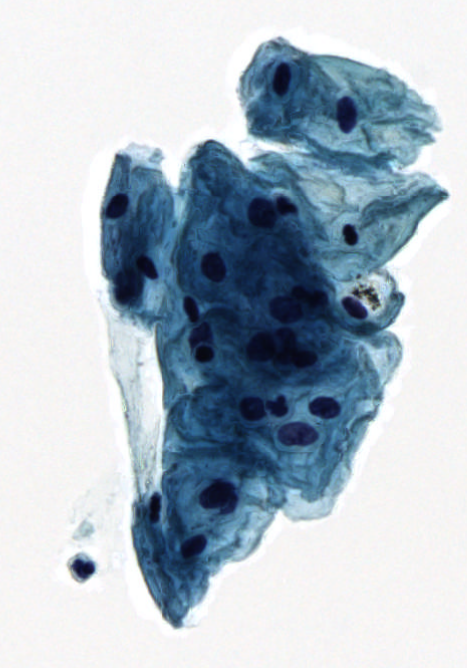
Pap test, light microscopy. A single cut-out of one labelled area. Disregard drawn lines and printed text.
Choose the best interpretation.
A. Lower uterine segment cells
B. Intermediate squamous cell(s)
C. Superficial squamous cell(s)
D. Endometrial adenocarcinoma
B. Intermediate squamous cell(s)